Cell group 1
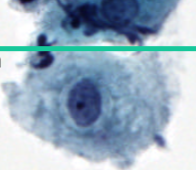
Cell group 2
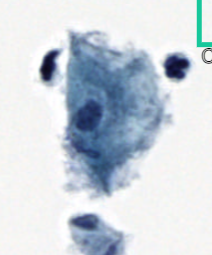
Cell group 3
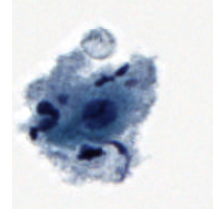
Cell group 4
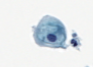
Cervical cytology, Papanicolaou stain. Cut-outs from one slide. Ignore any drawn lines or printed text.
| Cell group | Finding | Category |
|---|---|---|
| 1 | intermediate squamous cell(s) | normal cellular component |
| 2 | intermediate squamous cell(s) | normal cellular component |
| 3 | Gardnerella vaginalis (shift in flora suggestive of bacterial vaginosis) | organism |
| 4 | squamous metaplasia | non-neoplastic finding |